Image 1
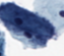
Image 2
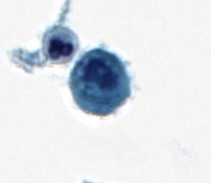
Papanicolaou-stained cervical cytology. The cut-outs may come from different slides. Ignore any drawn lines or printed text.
{"image_1": "Gardnerella vaginalis", "image_2": "parabasal cell(s)"}